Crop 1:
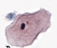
Papanicolaou-stained cervical cytology.
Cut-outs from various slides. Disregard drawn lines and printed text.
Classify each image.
This shows superficial squamous cell(s).
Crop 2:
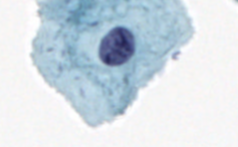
Intermediate squamous cell(s). Category: normal cellular component.